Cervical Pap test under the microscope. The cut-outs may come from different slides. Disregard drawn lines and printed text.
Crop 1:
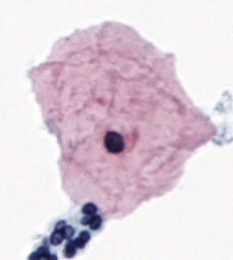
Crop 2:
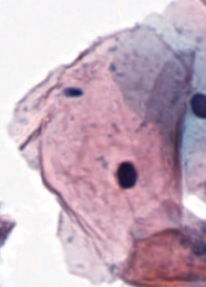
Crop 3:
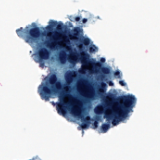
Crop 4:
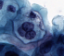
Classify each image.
Crop 1: superficial squamous cell(s)
Crop 2: superficial squamous cell(s)
Crop 3: high-grade squamous intraepithelial lesion (HSIL)
Crop 4: LSIL